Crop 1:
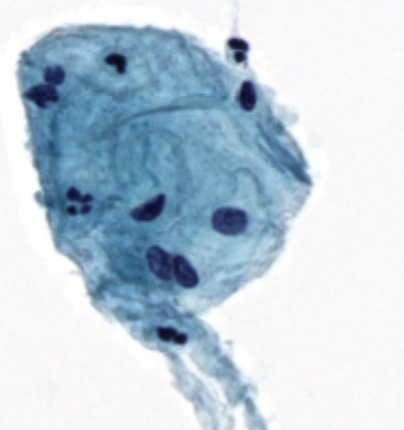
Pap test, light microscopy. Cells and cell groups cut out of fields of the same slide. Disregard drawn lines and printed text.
Intermediate squamous cell(s). Category: normal cellular component.
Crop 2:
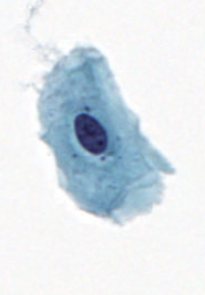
Read as intermediate squamous cell(s).
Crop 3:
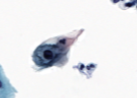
Interpretation: LSIL.
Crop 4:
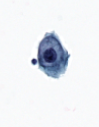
This shows LSIL.
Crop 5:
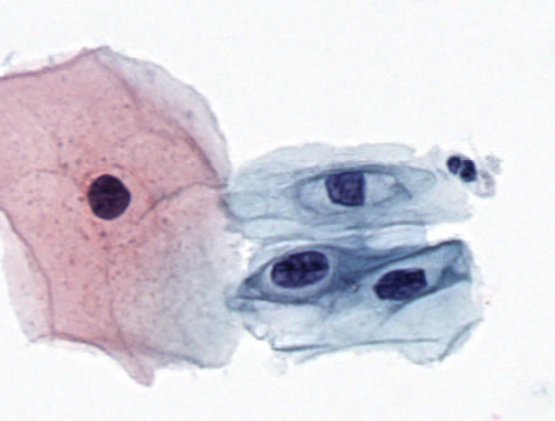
Read as LSIL.
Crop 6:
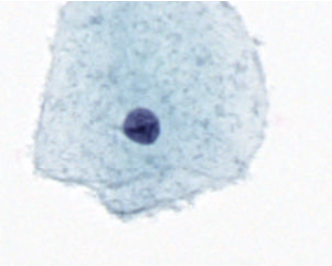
Read as intermediate squamous cell(s).